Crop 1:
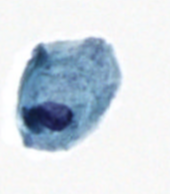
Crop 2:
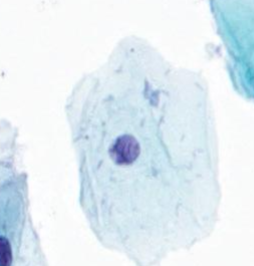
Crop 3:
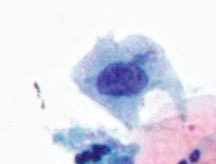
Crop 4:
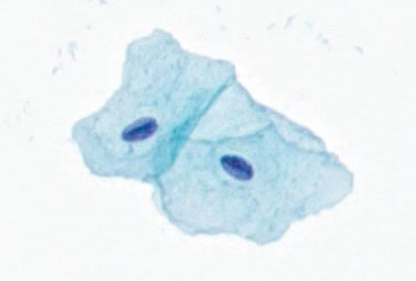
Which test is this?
Gynecologic cytology (Pap test).
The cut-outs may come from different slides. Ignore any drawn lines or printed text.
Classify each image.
Crop 1: intermediate squamous cell(s)
Crop 2: intermediate squamous cell(s)
Crop 3: ASC-US
Crop 4: intermediate squamous cell(s)